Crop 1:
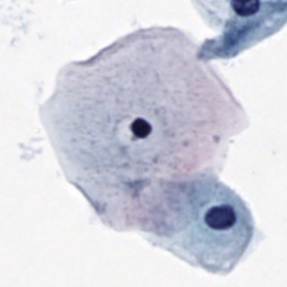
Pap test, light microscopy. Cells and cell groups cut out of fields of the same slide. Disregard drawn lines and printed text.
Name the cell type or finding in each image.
The finding here is superficial squamous cell(s).
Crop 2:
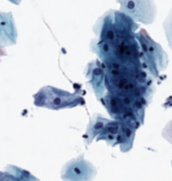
Candida spp.
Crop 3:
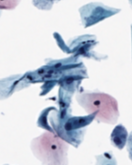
Squamous metaplasia.
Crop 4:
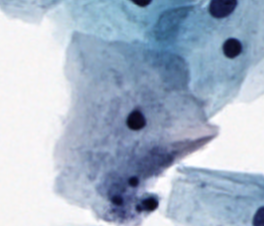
Seen here: superficial squamous cell(s) (category: normal cellular component).
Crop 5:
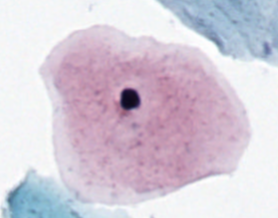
Seen here: superficial squamous cell(s) (category: normal cellular component).
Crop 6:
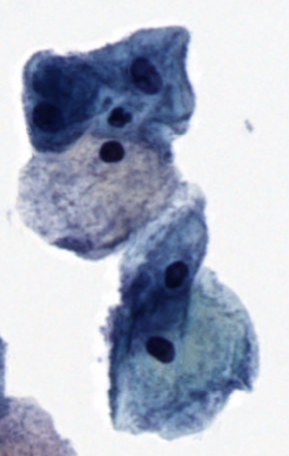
Superficial squamous cell(s). Category: normal cellular component.
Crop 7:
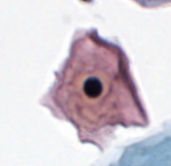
Interpretation: superficial squamous cell(s).
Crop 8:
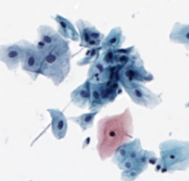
The finding here is Candida spp.